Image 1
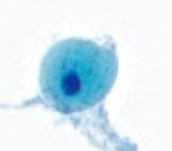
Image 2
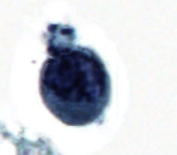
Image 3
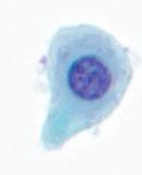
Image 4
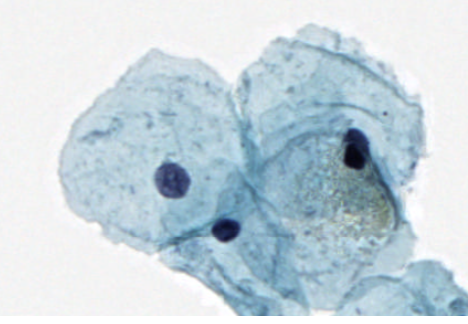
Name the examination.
Cervical Pap test under the microscope.
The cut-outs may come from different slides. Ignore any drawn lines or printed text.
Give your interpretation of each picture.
Image 1: squamous metaplasia
Image 2: atypical endocervical cells, favor neoplastic
Image 3: squamous metaplasia
Image 4: intermediate squamous cell(s)